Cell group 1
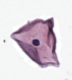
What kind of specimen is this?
Cervical Pap test under the microscope.
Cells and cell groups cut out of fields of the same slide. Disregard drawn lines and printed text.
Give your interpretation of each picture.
Atypical squamous cells of undetermined significance (ASC-US). Category: epithelial cell abnormality, squamous.
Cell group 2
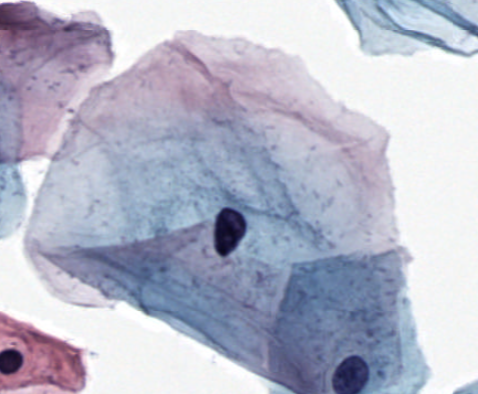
Intermediate squamous cell(s). Category: normal cellular component.
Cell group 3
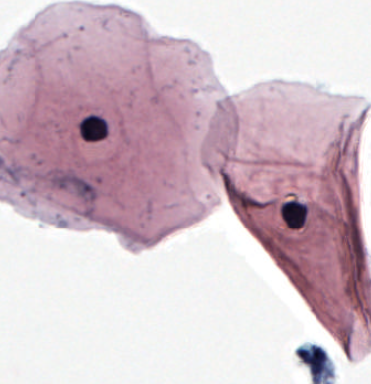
Superficial squamous cell(s). Category: normal cellular component.